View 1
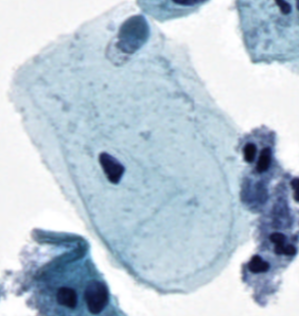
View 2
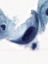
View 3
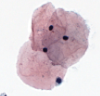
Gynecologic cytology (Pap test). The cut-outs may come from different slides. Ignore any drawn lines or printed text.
View 1: superficial squamous cell(s)
View 2: LSIL
View 3: superficial squamous cell(s)